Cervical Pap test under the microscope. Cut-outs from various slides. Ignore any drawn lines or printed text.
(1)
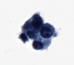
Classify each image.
This shows ASC-H.
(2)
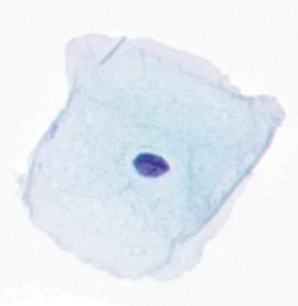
Seen here: superficial squamous cell(s) (category: normal cellular component).
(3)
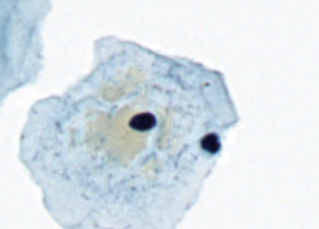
Superficial squamous cell(s).
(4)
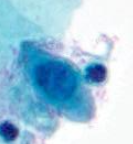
This shows squamous metaplasia.
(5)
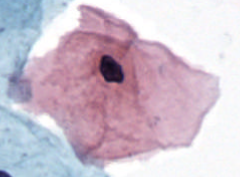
This shows superficial squamous cell(s).
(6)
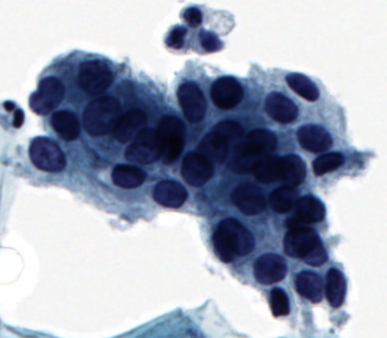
ASC-H.